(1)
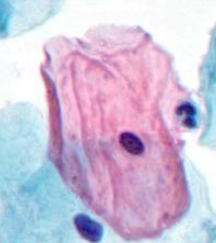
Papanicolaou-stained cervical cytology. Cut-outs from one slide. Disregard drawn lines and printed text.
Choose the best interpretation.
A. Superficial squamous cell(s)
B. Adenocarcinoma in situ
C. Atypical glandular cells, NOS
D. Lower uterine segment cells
A. Superficial squamous cell(s)
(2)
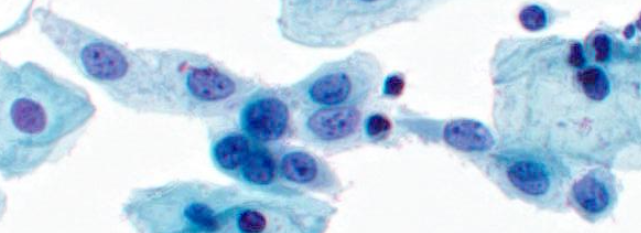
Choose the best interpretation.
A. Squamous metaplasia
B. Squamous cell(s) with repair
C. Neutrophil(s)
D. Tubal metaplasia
A. Squamous metaplasia
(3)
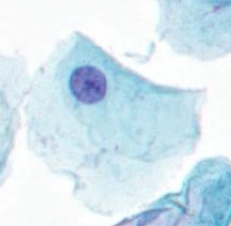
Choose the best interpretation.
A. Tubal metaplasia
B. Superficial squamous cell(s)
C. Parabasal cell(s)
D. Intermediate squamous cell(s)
D. Intermediate squamous cell(s)